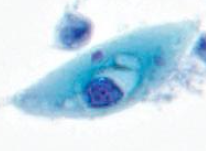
Cervical Pap test under the microscope.
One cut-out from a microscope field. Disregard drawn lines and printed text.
Squamous metaplasia. Category: non-neoplastic finding.